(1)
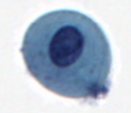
Cervical cytology, Papanicolaou stain.
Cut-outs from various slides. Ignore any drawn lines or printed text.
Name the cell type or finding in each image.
Interpretation: parabasal cell(s).
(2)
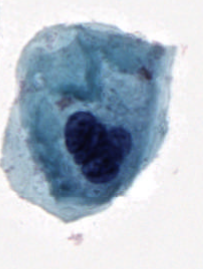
The finding here is ASC-US.
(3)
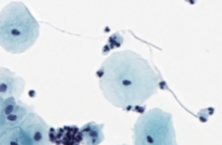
Interpretation: fungal organisms morphologically consistent with Candida spp.
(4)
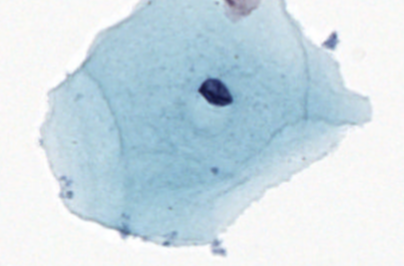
Read as superficial squamous cell(s).
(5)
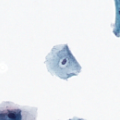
Interpretation: squamous cell(s) with a perinuclear halo.